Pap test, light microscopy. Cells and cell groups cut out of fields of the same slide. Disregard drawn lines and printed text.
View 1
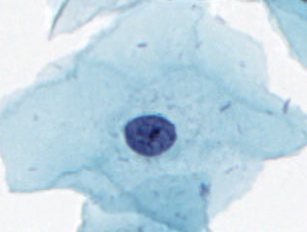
Finding: intermediate squamous cell(s)
Category: normal cellular component
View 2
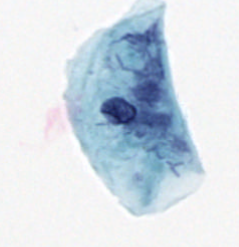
Finding: intermediate squamous cell(s)
Category: normal cellular component